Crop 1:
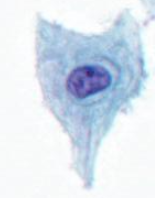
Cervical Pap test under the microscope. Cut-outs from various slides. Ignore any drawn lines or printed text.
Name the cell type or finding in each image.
Seen here: squamous metaplasia (category: non-neoplastic finding).
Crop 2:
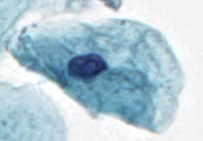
The finding here is intermediate squamous cell(s).
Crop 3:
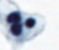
Read as polymorphonuclear neutrophil(s).
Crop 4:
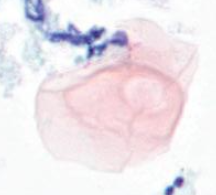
This shows superficial squamous cell(s).
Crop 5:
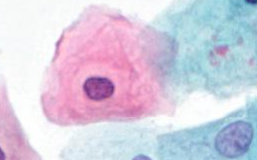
Keratotic change. Category: non-neoplastic finding.